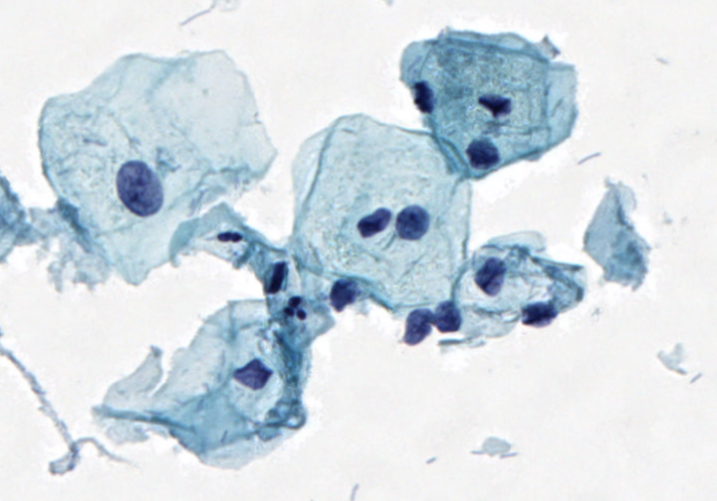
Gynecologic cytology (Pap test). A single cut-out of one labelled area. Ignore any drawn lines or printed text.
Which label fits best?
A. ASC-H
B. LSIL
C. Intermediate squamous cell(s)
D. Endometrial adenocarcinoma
C. Intermediate squamous cell(s)